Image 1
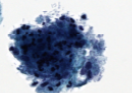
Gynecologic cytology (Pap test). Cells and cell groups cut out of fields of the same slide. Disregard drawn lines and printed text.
This shows polymorphonuclear neutrophil(s).
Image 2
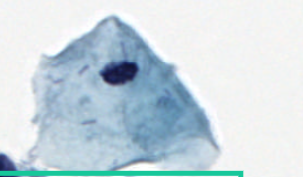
Intermediate squamous cell(s). Category: normal cellular component.
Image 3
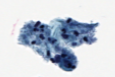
This shows polymorphonuclear neutrophil(s).
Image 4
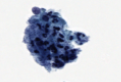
Read as polymorphonuclear neutrophil(s).
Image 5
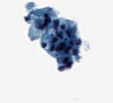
Polymorphonuclear neutrophil(s).